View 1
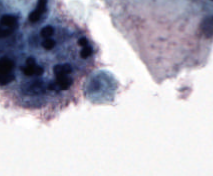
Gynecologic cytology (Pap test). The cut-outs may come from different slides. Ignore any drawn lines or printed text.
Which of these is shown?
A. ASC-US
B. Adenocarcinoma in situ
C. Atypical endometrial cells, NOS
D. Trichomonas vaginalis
D. Trichomonas vaginalis
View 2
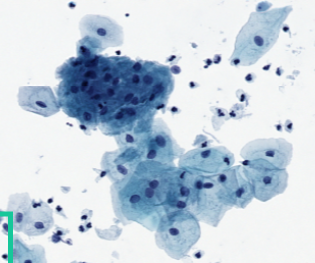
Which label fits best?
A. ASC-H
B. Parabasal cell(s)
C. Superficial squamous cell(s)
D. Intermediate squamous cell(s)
D. Intermediate squamous cell(s)
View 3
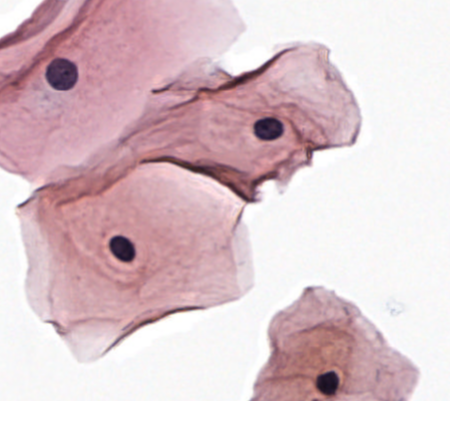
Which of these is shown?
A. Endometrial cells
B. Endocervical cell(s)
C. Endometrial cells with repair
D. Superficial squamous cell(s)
D. Superficial squamous cell(s)